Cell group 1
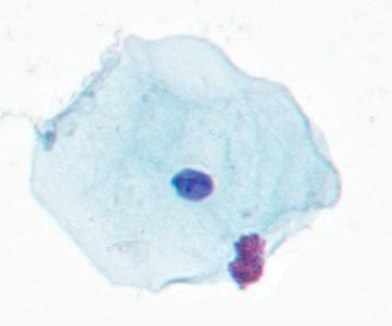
Papanicolaou-stained cervical cytology.
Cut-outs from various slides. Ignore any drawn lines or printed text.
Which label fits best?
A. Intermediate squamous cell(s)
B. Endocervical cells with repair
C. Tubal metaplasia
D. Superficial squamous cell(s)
A. Intermediate squamous cell(s)
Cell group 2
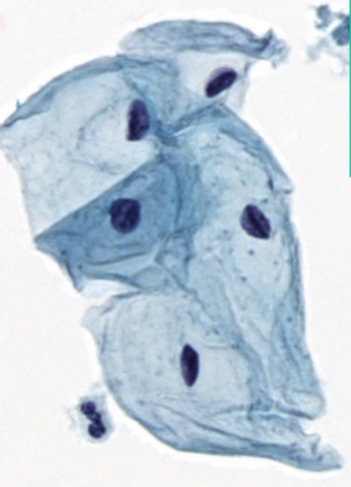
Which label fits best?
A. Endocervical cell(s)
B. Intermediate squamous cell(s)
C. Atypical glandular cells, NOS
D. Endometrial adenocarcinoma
B. Intermediate squamous cell(s)